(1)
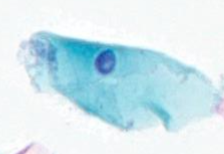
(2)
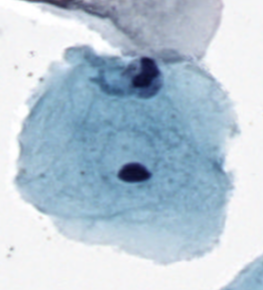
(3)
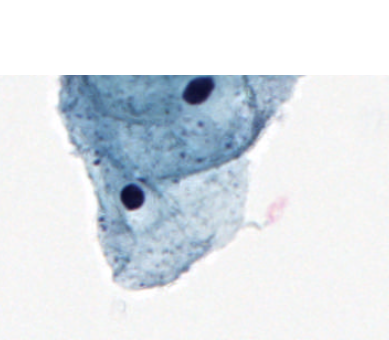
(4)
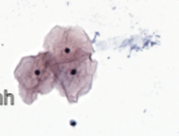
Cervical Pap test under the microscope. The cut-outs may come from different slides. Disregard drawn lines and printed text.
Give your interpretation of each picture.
Image 1: intermediate squamous cell(s)
Image 2: superficial squamous cell(s)
Image 3: intermediate squamous cell(s)
Image 4: superficial squamous cell(s)